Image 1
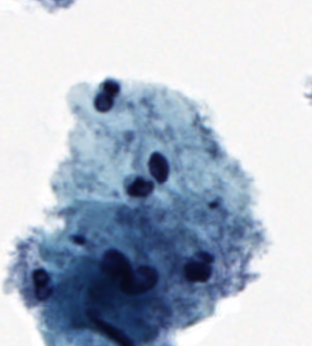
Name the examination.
Cervical cytology, Papanicolaou stain.
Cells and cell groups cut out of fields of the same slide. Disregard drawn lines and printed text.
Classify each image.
Seen here: Gardnerella vaginalis (shift in flora suggestive of bacterial vaginosis) (category: organism).
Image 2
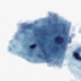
Gardnerella vaginalis (shift in flora suggestive of bacterial vaginosis).
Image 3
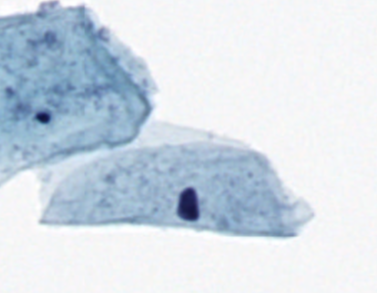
Intermediate squamous cell(s).
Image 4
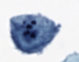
Gardnerella vaginalis (shift in flora suggestive of bacterial vaginosis).
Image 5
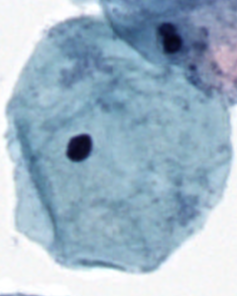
Read as superficial squamous cell(s).
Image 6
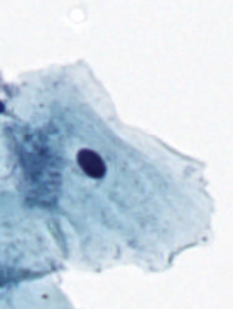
Read as superficial squamous cell(s).
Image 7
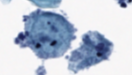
Interpretation: Gardnerella vaginalis (shift in flora suggestive of bacterial vaginosis).
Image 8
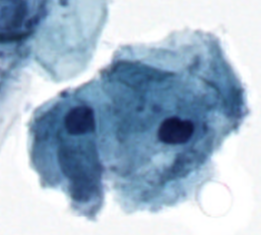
Interpretation: intermediate squamous cell(s).